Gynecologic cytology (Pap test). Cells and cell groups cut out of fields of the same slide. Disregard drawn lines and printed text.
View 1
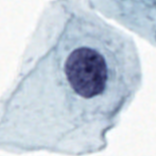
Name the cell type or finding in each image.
Interpretation: intermediate squamous cell(s).
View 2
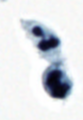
Neutrophil(s).
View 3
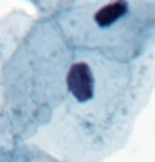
The finding here is intermediate squamous cell(s).